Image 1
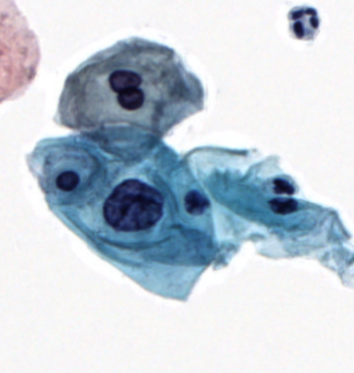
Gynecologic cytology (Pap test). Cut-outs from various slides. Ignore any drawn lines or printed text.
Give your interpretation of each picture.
The finding here is low-grade squamous intraepithelial lesion (LSIL).
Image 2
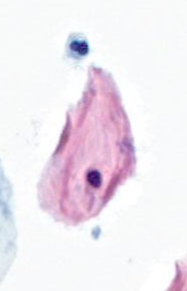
The finding here is superficial squamous cell(s).
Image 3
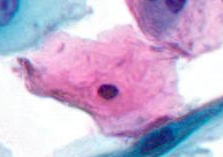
Interpretation: superficial squamous cell(s).
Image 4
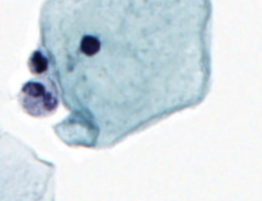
Seen here: superficial squamous cell(s) (category: normal cellular component).
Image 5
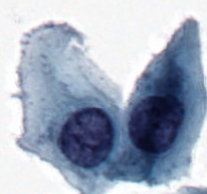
Atypical squamous cells, cannot exclude HSIL (ASC-H).
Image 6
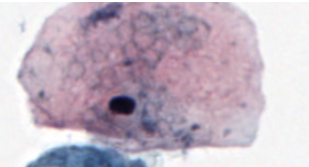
Superficial squamous cell(s).